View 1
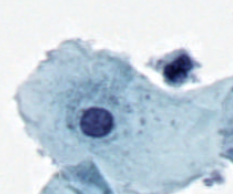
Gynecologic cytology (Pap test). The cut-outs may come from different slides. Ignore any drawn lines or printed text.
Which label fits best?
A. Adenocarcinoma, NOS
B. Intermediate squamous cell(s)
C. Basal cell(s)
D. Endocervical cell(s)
B. Intermediate squamous cell(s)
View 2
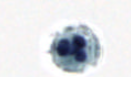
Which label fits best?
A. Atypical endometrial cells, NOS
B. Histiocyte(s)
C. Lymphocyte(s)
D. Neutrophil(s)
D. Neutrophil(s)